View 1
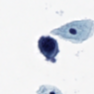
Pap test, light microscopy.
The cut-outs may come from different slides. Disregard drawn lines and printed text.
Atypical squamous cells, cannot exclude HSIL (ASC-H). Category: epithelial cell abnormality, squamous.
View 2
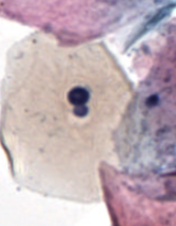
Read as superficial squamous cell(s).
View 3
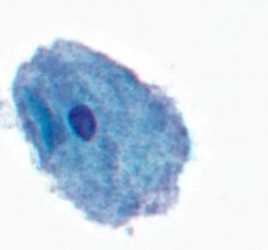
This shows Gardnerella vaginalis (shift in flora suggestive of bacterial vaginosis).
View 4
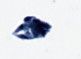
Squamous metaplasia. Category: non-neoplastic finding.
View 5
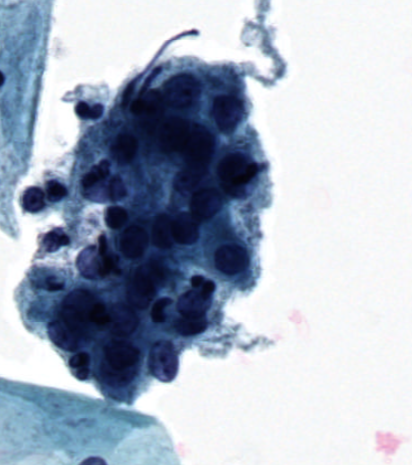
The finding here is atypical squamous cells, cannot exclude HSIL (ASC-H).
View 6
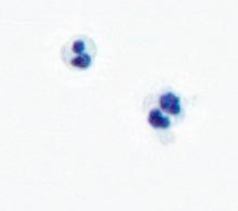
Interpretation: polymorphonuclear neutrophil(s).
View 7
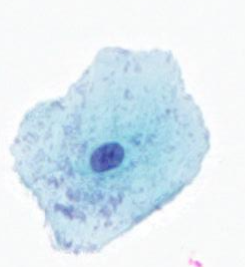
This shows intermediate squamous cell(s).
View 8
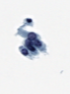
This shows endocervical glandular cell(s).